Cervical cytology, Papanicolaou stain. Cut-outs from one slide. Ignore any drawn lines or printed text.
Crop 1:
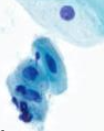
The finding here is squamous metaplasia.
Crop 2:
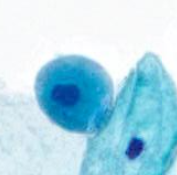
Seen here: squamous metaplasia (category: non-neoplastic finding).